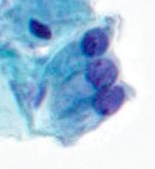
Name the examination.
Pap test, light microscopy.
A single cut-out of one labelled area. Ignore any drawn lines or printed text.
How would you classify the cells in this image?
Endocervical glandular cell(s). Category: normal cellular component.